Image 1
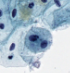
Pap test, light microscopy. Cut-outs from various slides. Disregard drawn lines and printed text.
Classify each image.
Parabasal cell(s).
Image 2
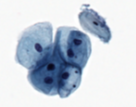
Intermediate squamous cell(s). Category: normal cellular component.
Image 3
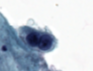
This shows atypical endocervical cells, NOS.
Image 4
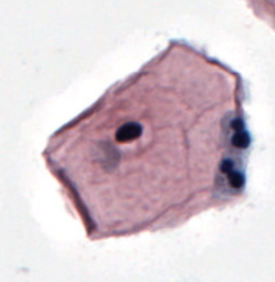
Superficial squamous cell(s). Category: normal cellular component.
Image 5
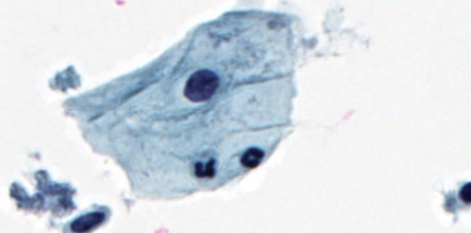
Seen here: intermediate squamous cell(s) (category: normal cellular component).
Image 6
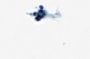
Read as polymorphonuclear neutrophil(s).